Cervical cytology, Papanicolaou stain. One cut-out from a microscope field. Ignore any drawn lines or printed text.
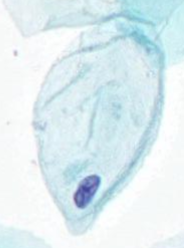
Interpretation: intermediate squamous cell(s).